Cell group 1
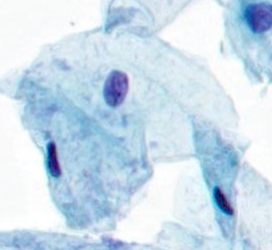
Papanicolaou-stained cervical cytology.
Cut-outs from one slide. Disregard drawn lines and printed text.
Atypical squamous cells of undetermined significance (ASC-US). Category: epithelial cell abnormality, squamous.
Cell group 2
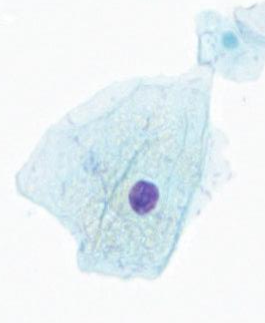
Atypical squamous cells of undetermined significance (ASC-US). Category: epithelial cell abnormality, squamous.
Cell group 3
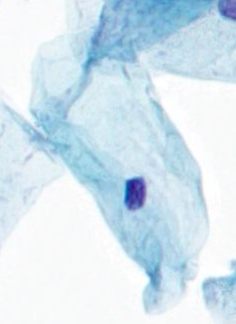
Seen here: atypical squamous cells of undetermined significance (ASC-US) (category: epithelial cell abnormality, squamous).
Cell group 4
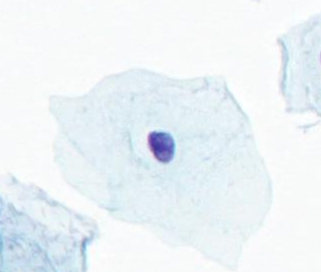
Interpretation: atypical squamous cells of undetermined significance (ASC-US).
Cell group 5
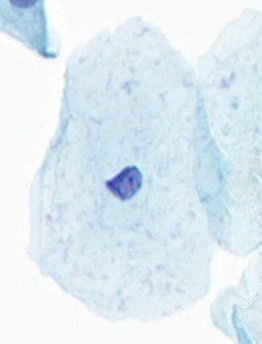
Interpretation: atypical squamous cells of undetermined significance (ASC-US).